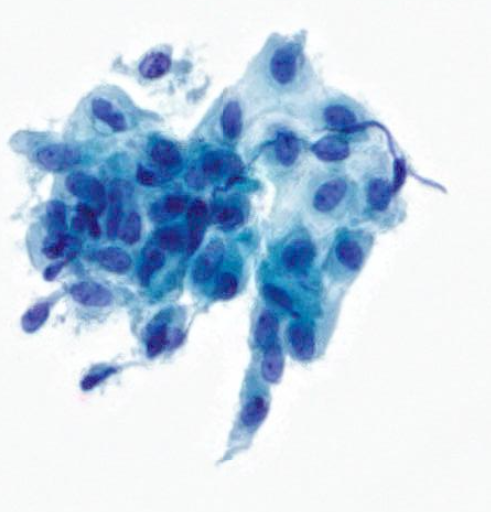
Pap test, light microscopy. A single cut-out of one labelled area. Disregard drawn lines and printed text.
Parabasal cell(s).